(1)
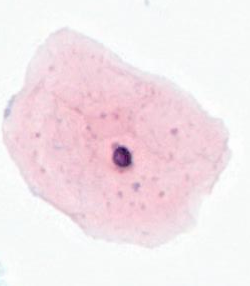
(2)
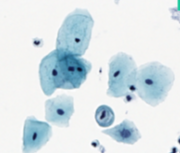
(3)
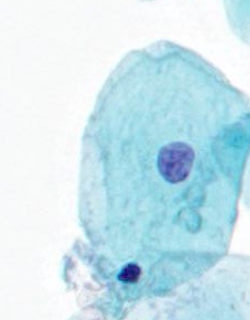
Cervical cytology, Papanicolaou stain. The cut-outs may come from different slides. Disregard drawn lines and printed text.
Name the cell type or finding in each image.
Image 1: superficial squamous cell(s)
Image 2: superficial squamous cell(s)
Image 3: intermediate squamous cell(s)